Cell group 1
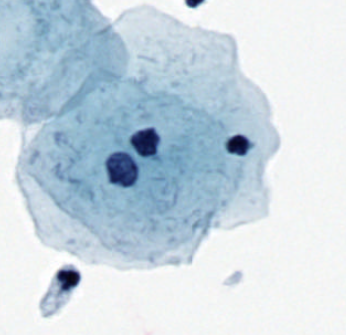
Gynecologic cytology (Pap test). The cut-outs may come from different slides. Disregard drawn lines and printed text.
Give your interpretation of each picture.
This shows intermediate squamous cell(s).
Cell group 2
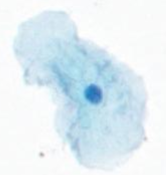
The finding here is intermediate squamous cell(s).